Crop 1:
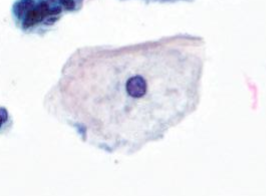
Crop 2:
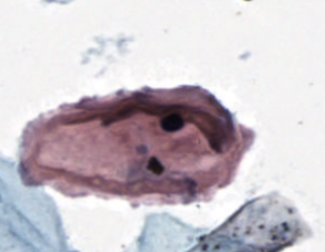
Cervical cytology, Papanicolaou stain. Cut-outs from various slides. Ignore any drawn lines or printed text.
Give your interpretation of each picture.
Crop 1: superficial squamous cell(s)
Crop 2: superficial squamous cell(s)